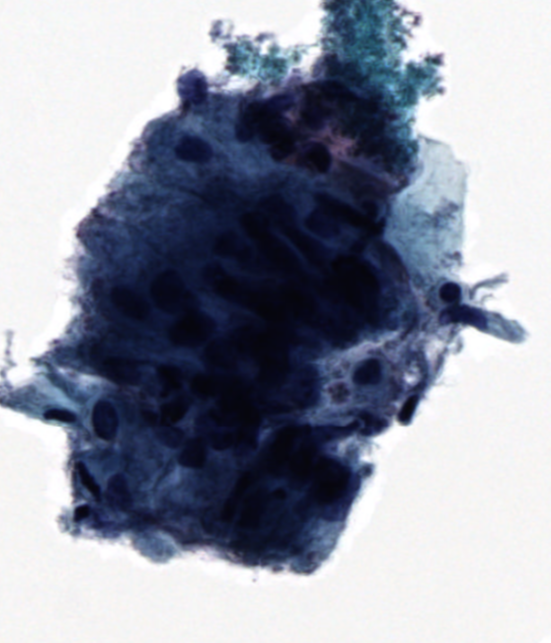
Gynecologic cytology (Pap test).
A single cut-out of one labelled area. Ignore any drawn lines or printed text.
Endocervical glandular cell(s). Category: normal cellular component.